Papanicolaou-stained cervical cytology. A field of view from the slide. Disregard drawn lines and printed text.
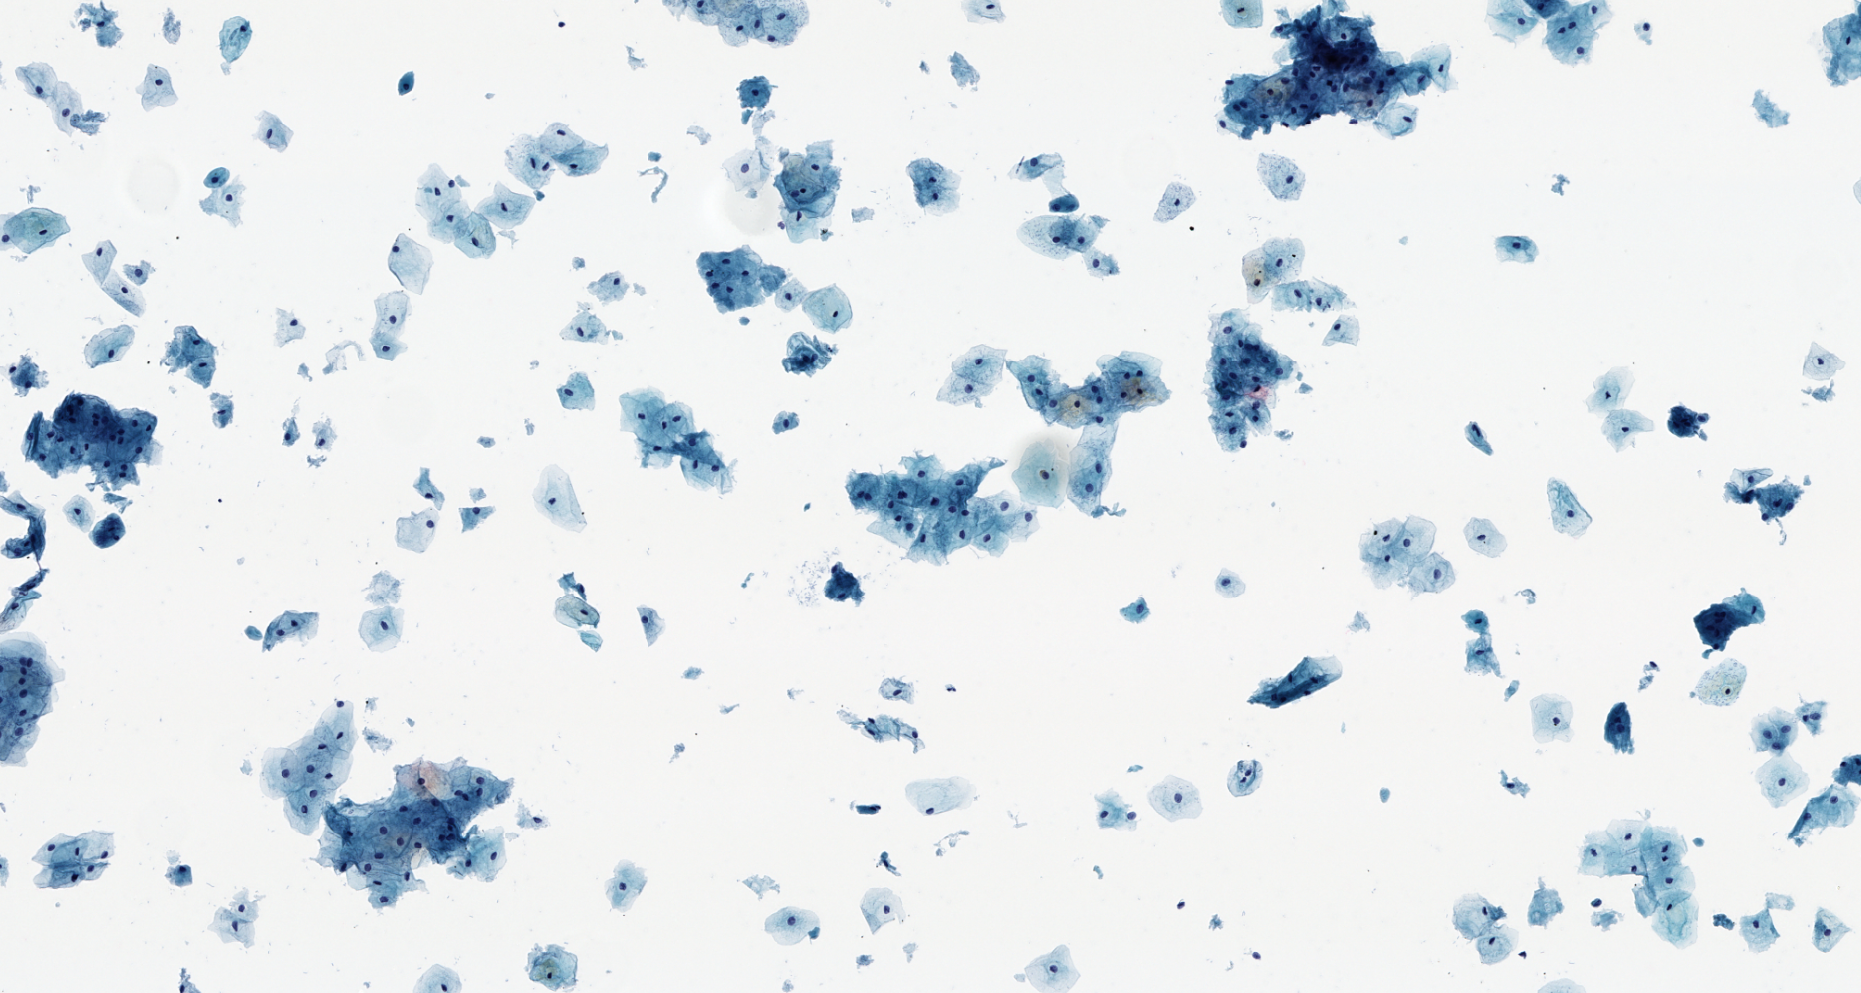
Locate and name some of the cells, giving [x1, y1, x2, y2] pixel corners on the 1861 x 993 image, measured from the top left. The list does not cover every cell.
1. Superficial squamous cell(s): [343, 101, 631, 371]
2. Superficial squamous cell(s): [1000, 424, 1085, 515]
3. Intermediate squamous cell(s): [1338, 503, 1520, 609]